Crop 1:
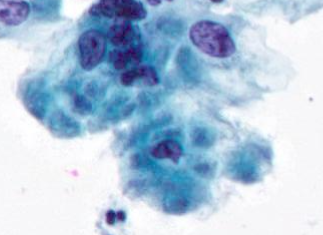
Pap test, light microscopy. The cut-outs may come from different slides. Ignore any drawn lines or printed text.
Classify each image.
This shows Trichomonas vaginalis.
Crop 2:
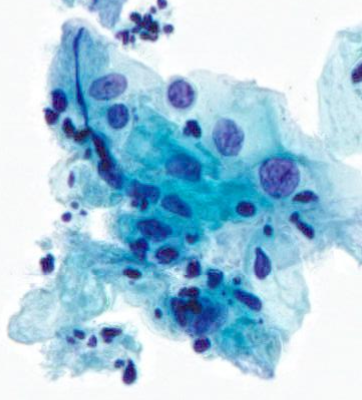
Read as LSIL.
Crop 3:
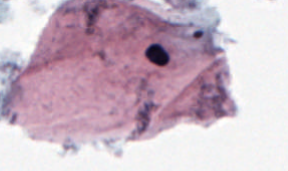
Superficial squamous cell(s). Category: normal cellular component.
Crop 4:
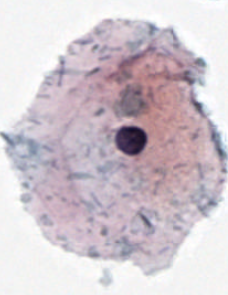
Interpretation: superficial squamous cell(s).
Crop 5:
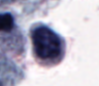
Histiocyte(s).
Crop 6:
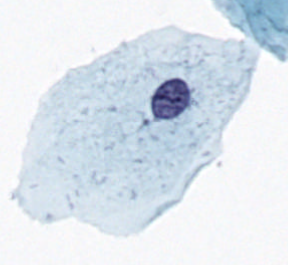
Interpretation: intermediate squamous cell(s).